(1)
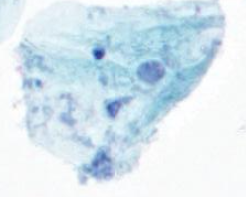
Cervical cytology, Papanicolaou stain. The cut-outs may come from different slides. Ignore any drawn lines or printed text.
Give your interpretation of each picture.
The finding here is shift in flora suggestive of bacterial vaginosis.
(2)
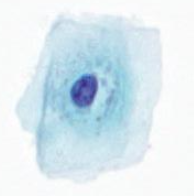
Interpretation: intermediate squamous cell(s).
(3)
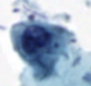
Seen here: squamous metaplasia (category: non-neoplastic finding).
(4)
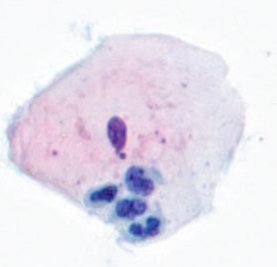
This shows superficial squamous cell(s).
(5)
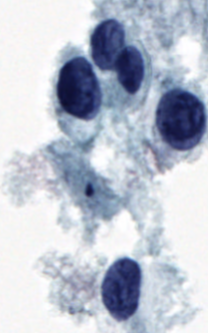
Seen here: HSIL (category: epithelial cell abnormality, squamous).